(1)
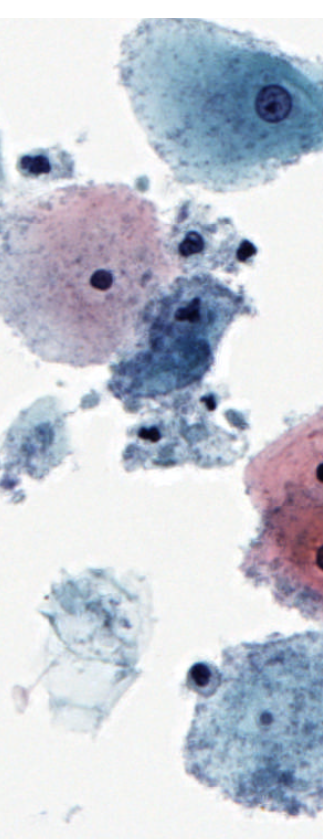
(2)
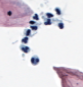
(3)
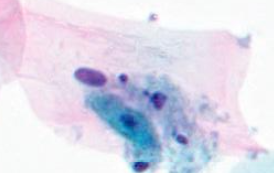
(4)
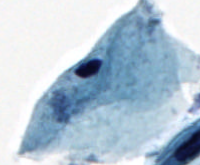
Cervical cytology, Papanicolaou stain.
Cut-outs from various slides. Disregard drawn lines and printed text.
Image 1: Gardnerella vaginalis (shift in flora suggestive of bacterial vaginosis)
Image 2: neutrophil(s)
Image 3: superficial squamous cell(s)
Image 4: intermediate squamous cell(s)